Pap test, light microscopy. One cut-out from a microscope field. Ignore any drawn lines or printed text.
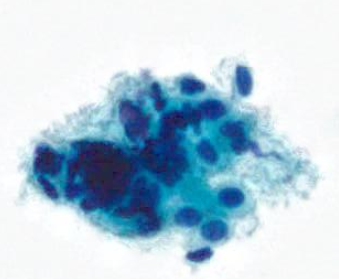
Interpretation: atypical squamous cells, cannot exclude HSIL (ASC-H).